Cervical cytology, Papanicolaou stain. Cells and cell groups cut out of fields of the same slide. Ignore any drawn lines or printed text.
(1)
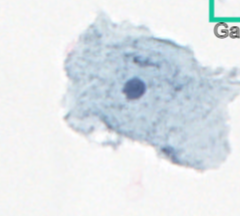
Seen here: superficial squamous cell(s) (category: normal cellular component).
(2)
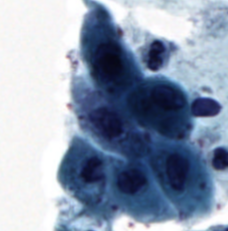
Interpretation: ASC-H.
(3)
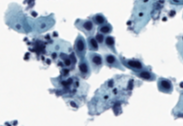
This shows high-grade squamous intraepithelial lesion (HSIL).
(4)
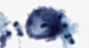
Interpretation: shift in flora suggestive of bacterial vaginosis.
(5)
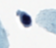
Read as ASC-H.
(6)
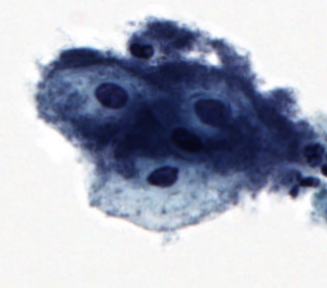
Shift in flora suggestive of bacterial vaginosis.